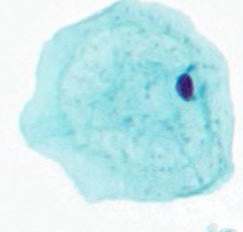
Cervical Pap test under the microscope.
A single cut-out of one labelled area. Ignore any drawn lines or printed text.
{"finding": "superficial squamous cell(s)", "category": "normal cellular component"}